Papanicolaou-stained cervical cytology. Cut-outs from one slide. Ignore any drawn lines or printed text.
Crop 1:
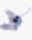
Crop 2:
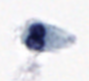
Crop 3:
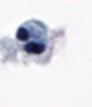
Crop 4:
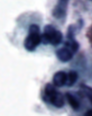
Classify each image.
Crop 1: neutrophil(s)
Crop 2: neutrophil(s)
Crop 3: neutrophil(s)
Crop 4: neutrophil(s)